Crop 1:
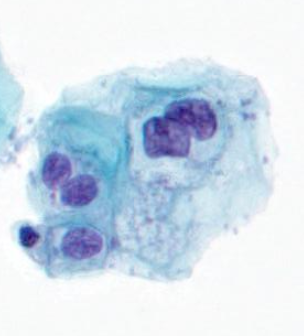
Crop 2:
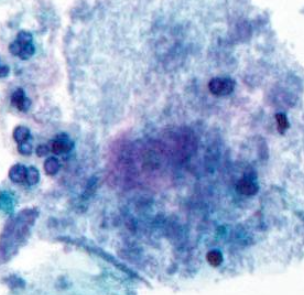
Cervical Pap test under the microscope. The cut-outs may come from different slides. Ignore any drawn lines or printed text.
Crop 1: LSIL
Crop 2: Gardnerella vaginalis